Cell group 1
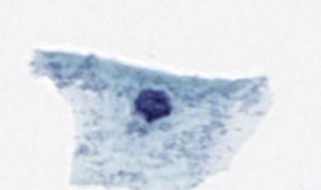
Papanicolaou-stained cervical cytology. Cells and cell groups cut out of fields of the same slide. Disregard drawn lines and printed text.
Finding: superficial squamous cell(s)
Category: normal cellular component
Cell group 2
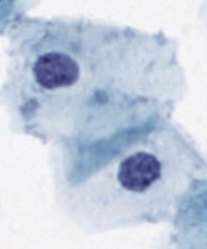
Finding: intermediate squamous cell(s)
Category: normal cellular component
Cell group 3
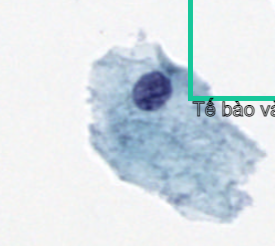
Finding: intermediate squamous cell(s)
Category: normal cellular component
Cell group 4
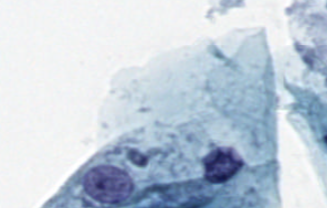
Finding: intermediate squamous cell(s)
Category: normal cellular component